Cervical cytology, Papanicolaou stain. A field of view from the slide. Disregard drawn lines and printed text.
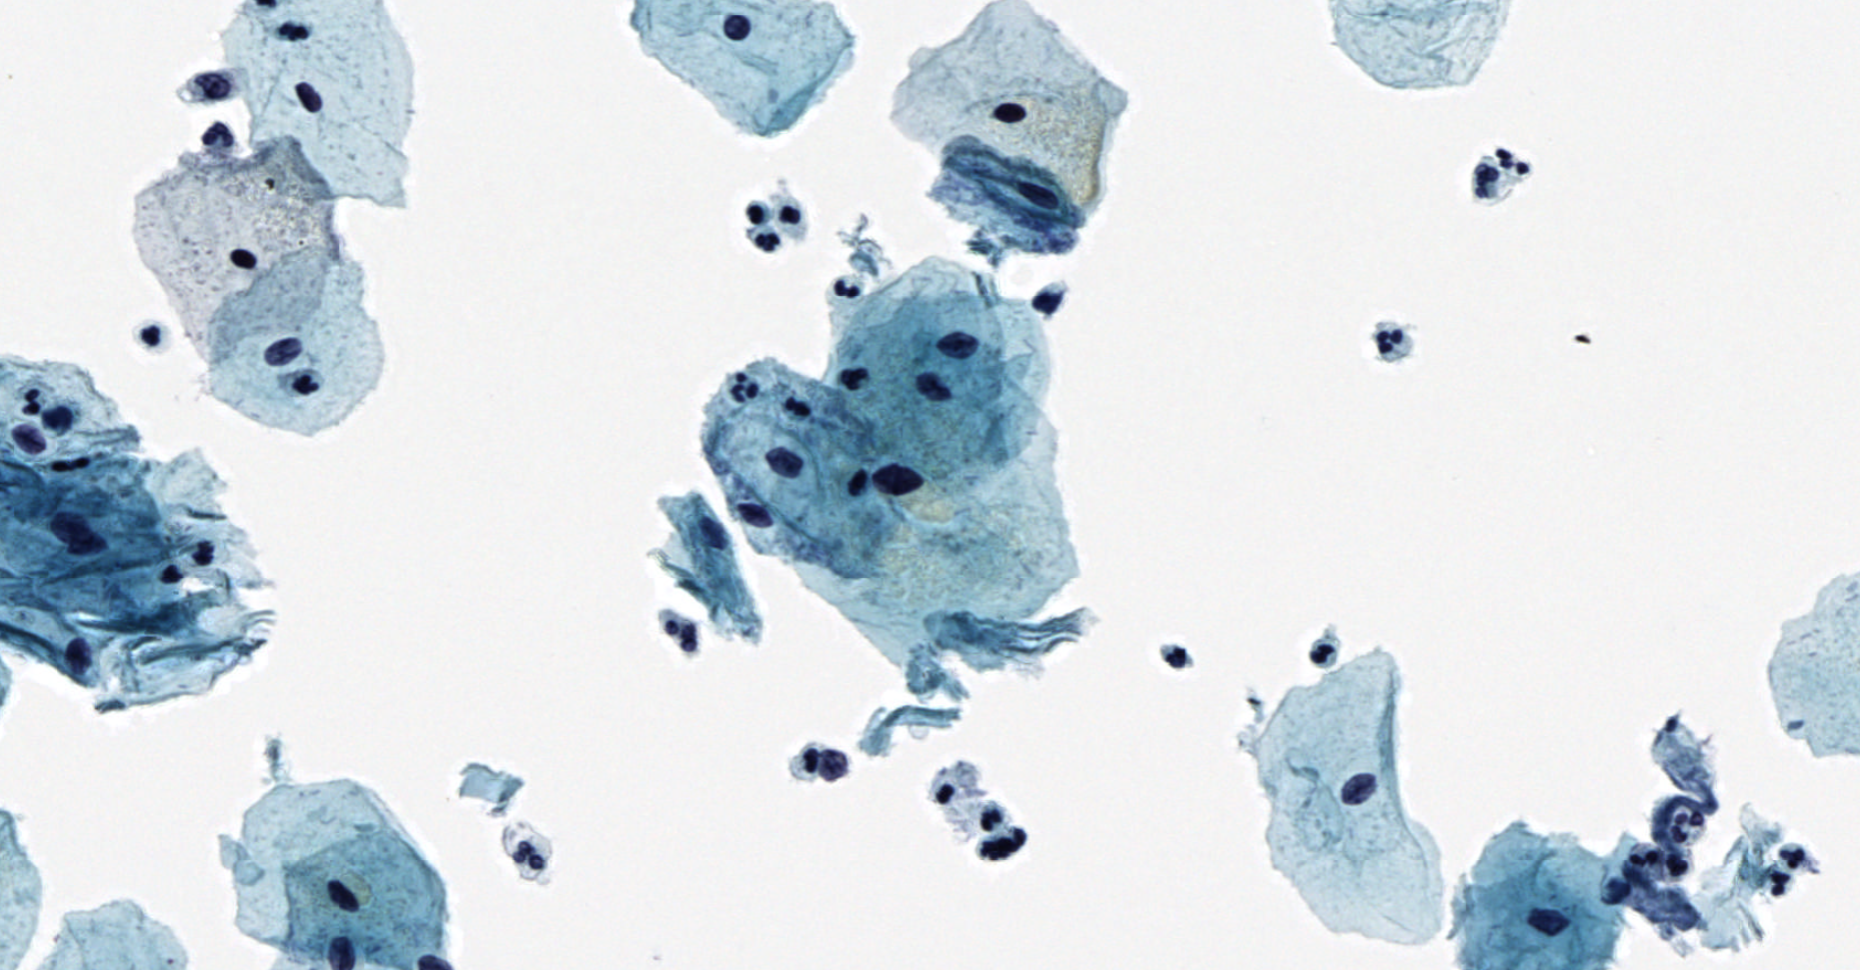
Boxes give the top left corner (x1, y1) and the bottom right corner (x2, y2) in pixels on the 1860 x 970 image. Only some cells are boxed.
- x1=118, y1=115, x2=436, y2=446: intermediate squamous cell(s)
- x1=218, y1=763, x2=455, y2=967: intermediate squamous cell(s)
- x1=624, y1=0, x2=884, y2=174: intermediate squamous cell(s)
- x1=669, y1=277, x2=1105, y2=686: intermediate squamous cell(s)
- x1=871, y1=13, x2=1146, y2=241: intermediate squamous cell(s)
- x1=1193, y1=594, x2=1457, y2=932: intermediate squamous cell(s)